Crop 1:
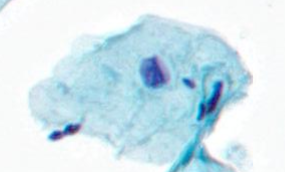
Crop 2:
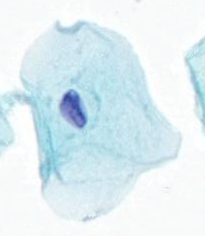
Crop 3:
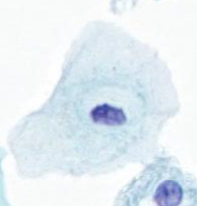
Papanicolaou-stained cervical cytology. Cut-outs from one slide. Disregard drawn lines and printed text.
{"crop_1": "intermediate squamous cell(s)", "crop_2": "intermediate squamous cell(s)", "crop_3": "intermediate squamous cell(s)"}